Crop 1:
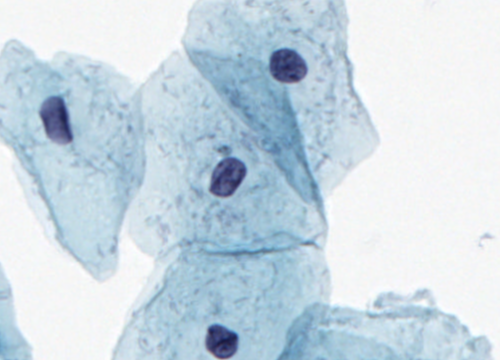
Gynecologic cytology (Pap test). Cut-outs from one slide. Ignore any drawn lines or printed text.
Intermediate squamous cell(s). Category: normal cellular component.
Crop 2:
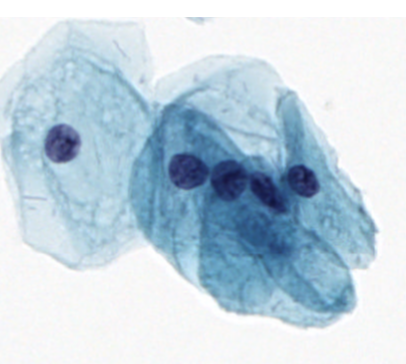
Read as intermediate squamous cell(s).
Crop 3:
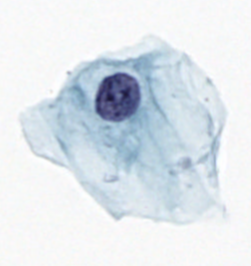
Read as intermediate squamous cell(s).
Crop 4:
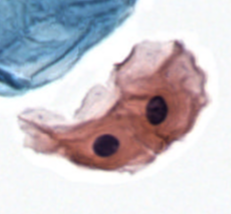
Superficial squamous cell(s). Category: normal cellular component.
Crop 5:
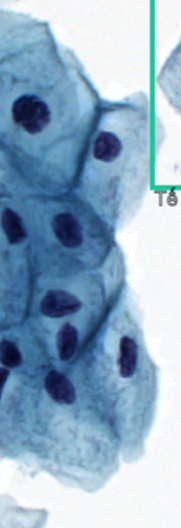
Intermediate squamous cell(s).